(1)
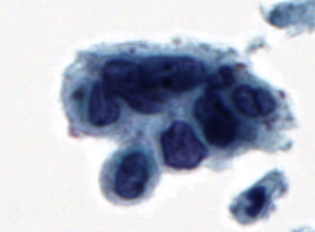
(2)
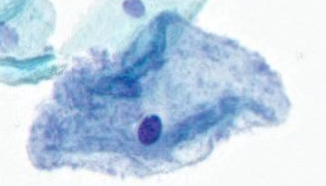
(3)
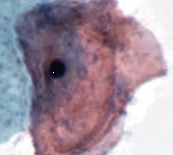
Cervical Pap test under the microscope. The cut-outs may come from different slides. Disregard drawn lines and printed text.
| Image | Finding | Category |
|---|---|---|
| 1 | high-grade squamous intraepithelial lesion (HSIL) | epithelial cell abnormality, squamous |
| 2 | shift in flora suggestive of bacterial vaginosis | organism |
| 3 | superficial squamous cell(s) | normal cellular component |